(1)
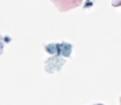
Cervical cytology, Papanicolaou stain.
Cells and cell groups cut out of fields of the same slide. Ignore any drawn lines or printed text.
Read as Trichomonas vaginalis.
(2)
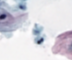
The finding here is Trichomonas vaginalis.
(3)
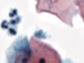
Seen here: Trichomonas vaginalis (category: organism).
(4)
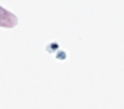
Trichomonas vaginalis.
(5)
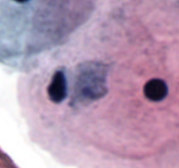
Interpretation: Trichomonas vaginalis.